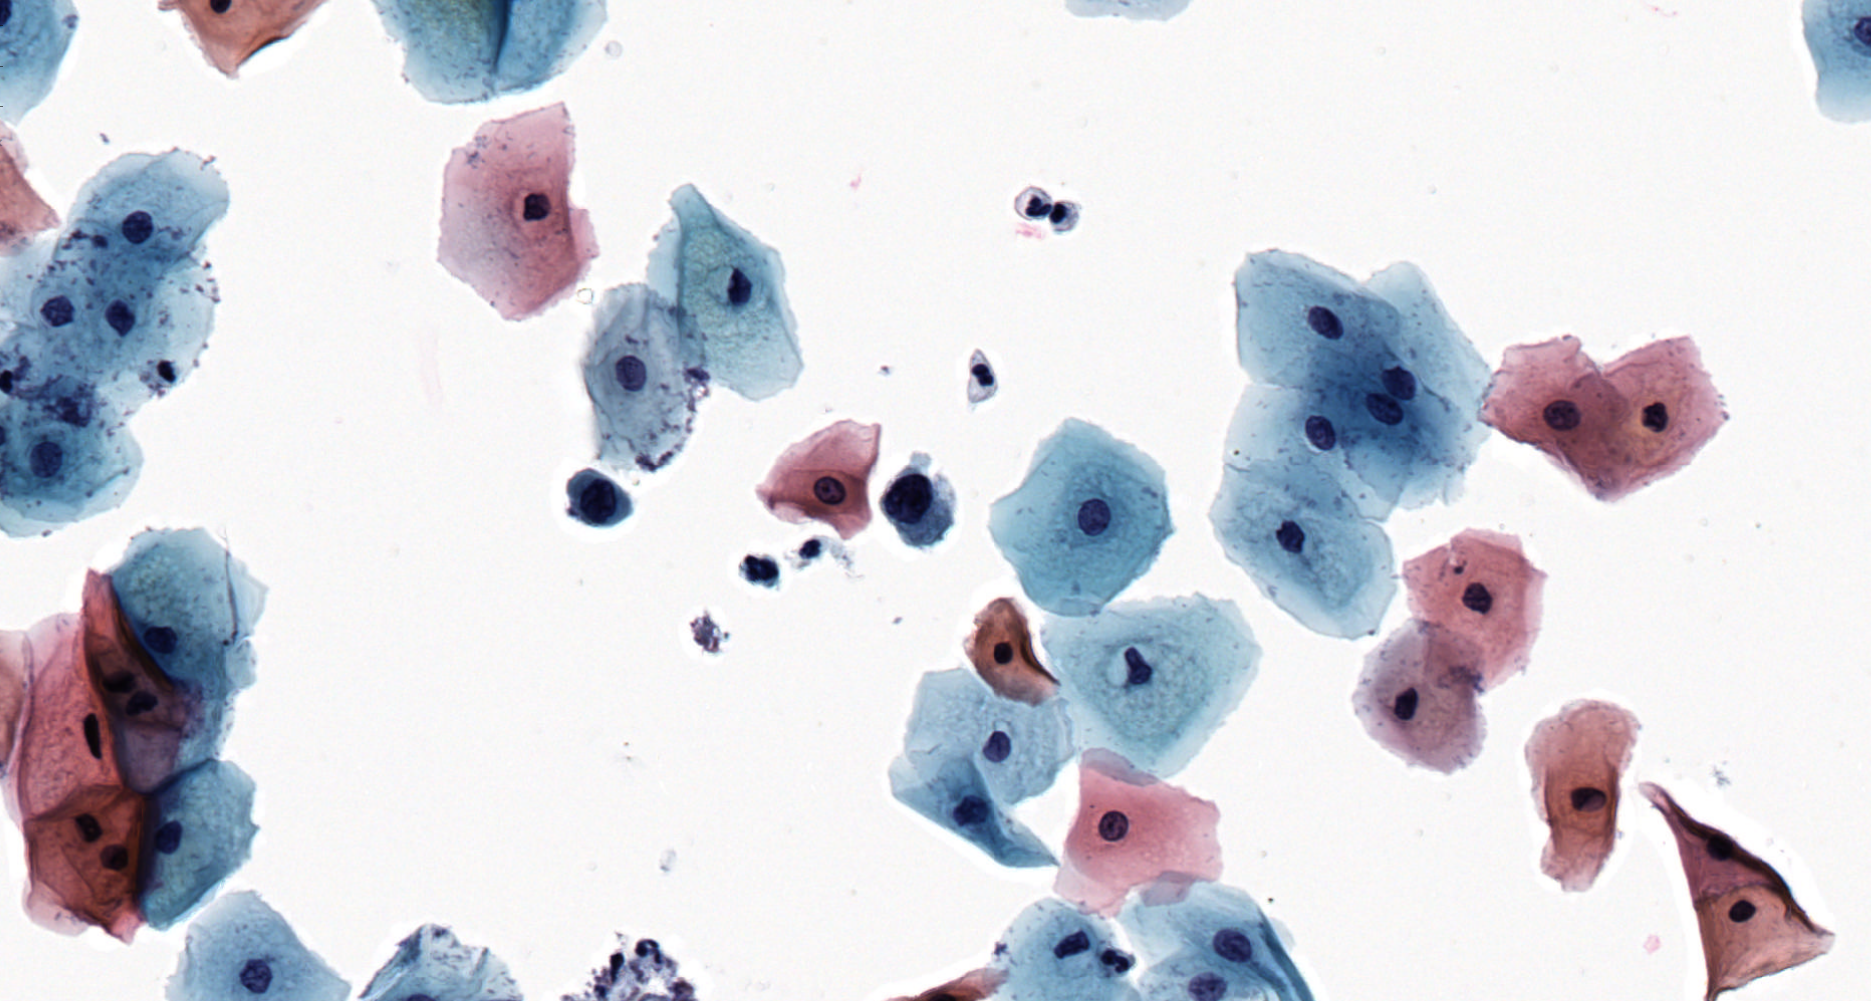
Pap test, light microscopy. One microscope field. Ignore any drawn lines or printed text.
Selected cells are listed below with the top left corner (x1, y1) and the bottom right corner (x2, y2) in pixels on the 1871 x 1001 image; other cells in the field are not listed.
Superficial squamous cell(s) at x1=381, y1=91, x2=625, y2=333
Superficial squamous cell(s) at x1=647, y1=165, x2=856, y2=416
Superficial squamous cell(s) at x1=1345, y1=518, x2=1661, y2=913
Superficial squamous cell(s) at x1=1453, y1=324, x2=1787, y2=518